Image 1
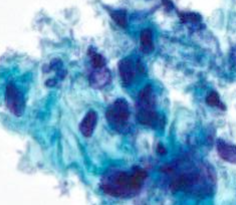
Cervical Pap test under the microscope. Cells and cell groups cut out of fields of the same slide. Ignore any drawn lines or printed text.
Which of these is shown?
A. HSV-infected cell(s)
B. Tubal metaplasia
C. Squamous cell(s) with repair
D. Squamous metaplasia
A. HSV-infected cell(s)
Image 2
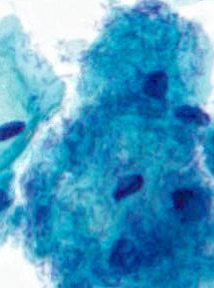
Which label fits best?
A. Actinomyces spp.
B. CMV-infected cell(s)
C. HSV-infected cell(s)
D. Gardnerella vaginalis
D. Gardnerella vaginalis